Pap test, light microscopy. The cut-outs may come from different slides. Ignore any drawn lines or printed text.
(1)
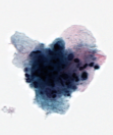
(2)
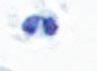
Image 1: polymorphonuclear neutrophil(s)
Image 2: polymorphonuclear neutrophil(s)